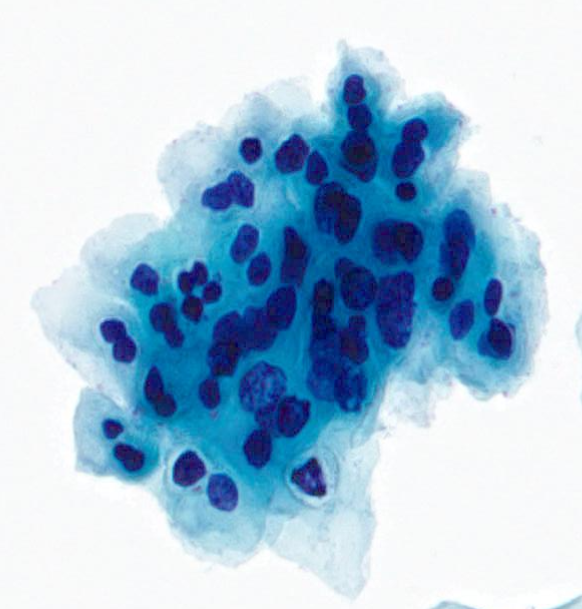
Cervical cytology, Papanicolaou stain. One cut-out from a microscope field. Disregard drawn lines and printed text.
Finding: ASC-H
Category: epithelial cell abnormality, squamous